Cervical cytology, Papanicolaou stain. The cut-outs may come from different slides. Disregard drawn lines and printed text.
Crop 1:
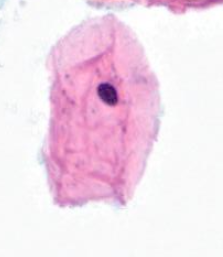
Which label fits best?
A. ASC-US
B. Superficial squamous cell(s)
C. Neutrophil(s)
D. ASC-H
B. Superficial squamous cell(s)
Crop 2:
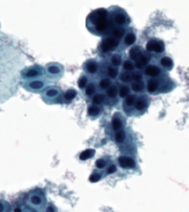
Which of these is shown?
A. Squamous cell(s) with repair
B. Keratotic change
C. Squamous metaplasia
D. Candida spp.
C. Squamous metaplasia
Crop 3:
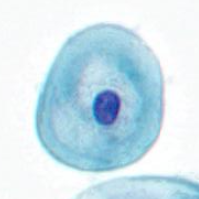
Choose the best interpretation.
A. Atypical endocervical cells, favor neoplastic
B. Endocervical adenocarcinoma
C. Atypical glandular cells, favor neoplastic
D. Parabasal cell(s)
D. Parabasal cell(s)